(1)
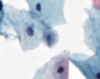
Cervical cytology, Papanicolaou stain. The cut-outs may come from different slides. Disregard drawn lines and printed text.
Read as Trichomonas vaginalis.
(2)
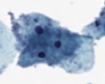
This shows shift in flora suggestive of bacterial vaginosis.
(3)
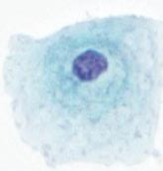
Seen here: intermediate squamous cell(s) (category: normal cellular component).
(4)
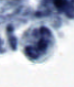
This shows neutrophil(s).